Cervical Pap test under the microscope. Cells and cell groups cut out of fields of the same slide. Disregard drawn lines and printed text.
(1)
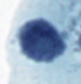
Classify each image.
Trichomonas vaginalis. Category: organism.
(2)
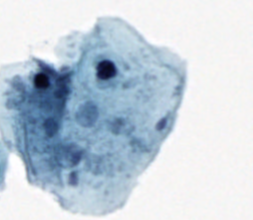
Seen here: intermediate squamous cell(s) (category: normal cellular component).
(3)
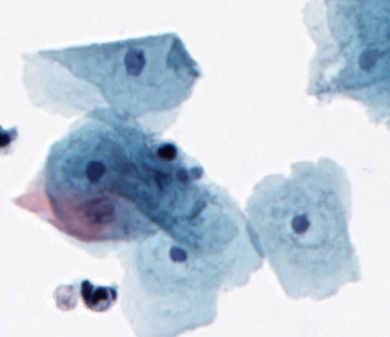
The finding here is intermediate squamous cell(s).
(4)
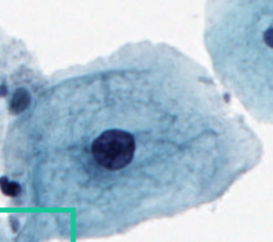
Seen here: atypical squamous cells of undetermined significance (ASC-US) (category: epithelial cell abnormality, squamous).
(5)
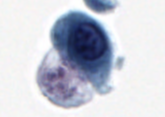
Read as squamous cell(s) with repair.
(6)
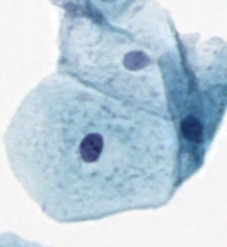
The finding here is intermediate squamous cell(s).
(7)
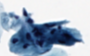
Squamous metaplasia. Category: non-neoplastic finding.
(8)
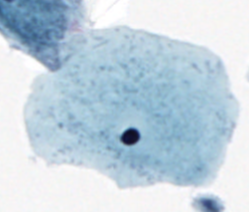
Superficial squamous cell(s).